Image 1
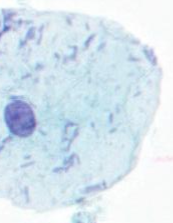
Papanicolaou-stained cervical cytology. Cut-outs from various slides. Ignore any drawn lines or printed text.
Seen here: intermediate squamous cell(s) (category: normal cellular component).
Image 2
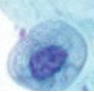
Interpretation: squamous metaplasia.